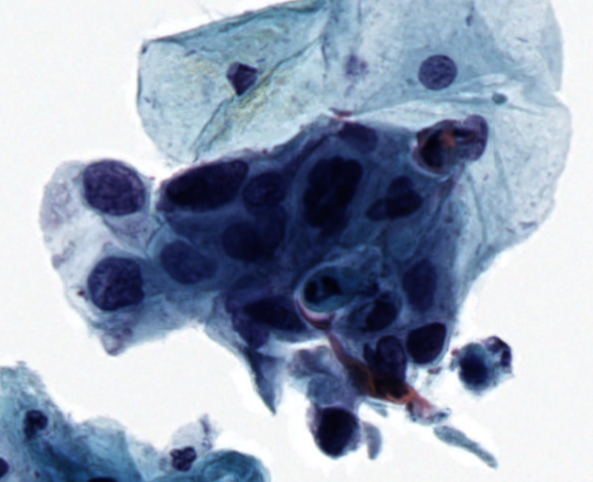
Papanicolaou-stained cervical cytology.
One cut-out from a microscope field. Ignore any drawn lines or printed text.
{"finding": "HSIL", "category": "epithelial cell abnormality, squamous"}